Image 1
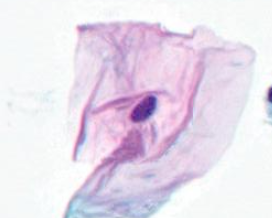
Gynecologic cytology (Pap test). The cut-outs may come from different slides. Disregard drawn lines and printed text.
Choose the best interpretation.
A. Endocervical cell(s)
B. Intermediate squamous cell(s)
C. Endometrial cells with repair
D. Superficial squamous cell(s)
D. Superficial squamous cell(s)
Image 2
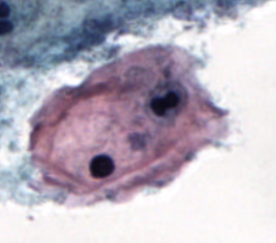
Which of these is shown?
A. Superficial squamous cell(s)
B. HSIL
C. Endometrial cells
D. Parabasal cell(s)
A. Superficial squamous cell(s)
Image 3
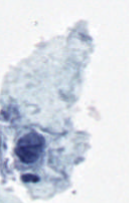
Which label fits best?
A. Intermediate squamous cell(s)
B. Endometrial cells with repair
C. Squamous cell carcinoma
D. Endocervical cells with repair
A. Intermediate squamous cell(s)